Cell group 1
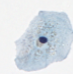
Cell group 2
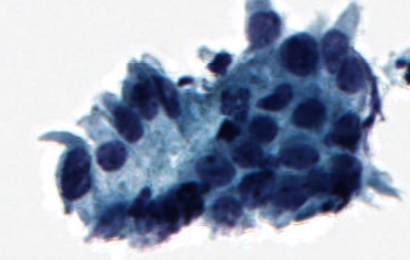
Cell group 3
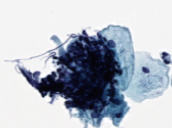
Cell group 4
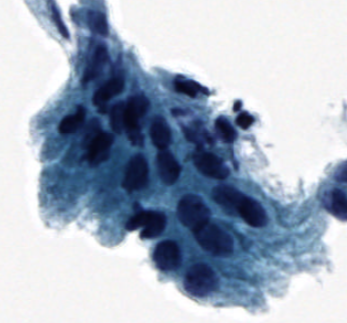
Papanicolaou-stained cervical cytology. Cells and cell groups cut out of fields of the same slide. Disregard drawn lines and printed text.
Cell group 1: superficial squamous cell(s)
Cell group 2: endocervical cell(s)
Cell group 3: polymorphonuclear neutrophil(s)
Cell group 4: squamous cell(s) with repair